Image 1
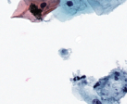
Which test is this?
Papanicolaou-stained cervical cytology.
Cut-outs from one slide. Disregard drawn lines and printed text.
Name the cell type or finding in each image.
Seen here: Trichomonas vaginalis (category: organism).
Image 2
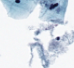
Trichomonas vaginalis. Category: organism.